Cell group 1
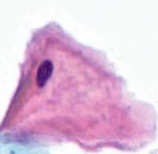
Papanicolaou-stained cervical cytology.
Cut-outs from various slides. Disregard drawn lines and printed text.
Interpretation: superficial squamous cell(s).
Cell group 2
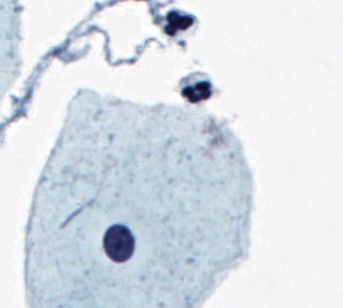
This shows intermediate squamous cell(s).
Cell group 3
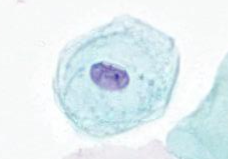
Interpretation: parabasal cell(s).
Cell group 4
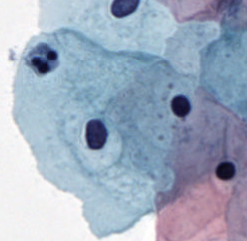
Interpretation: superficial squamous cell(s).
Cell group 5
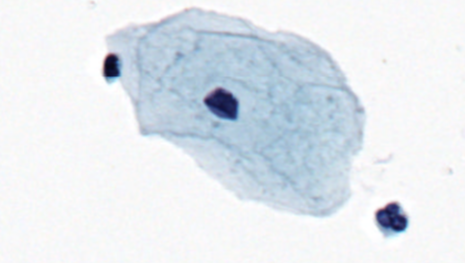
Intermediate squamous cell(s).
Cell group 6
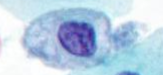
ASC-H. Category: epithelial cell abnormality, squamous.